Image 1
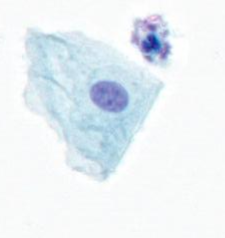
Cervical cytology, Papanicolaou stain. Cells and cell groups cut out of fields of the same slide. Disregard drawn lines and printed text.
Read as intermediate squamous cell(s).
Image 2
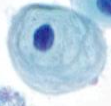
Interpretation: intermediate squamous cell(s).
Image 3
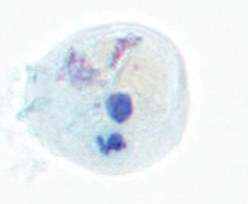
This shows intermediate squamous cell(s).
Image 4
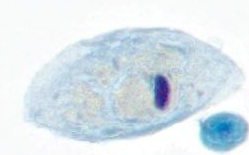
This shows intermediate squamous cell(s).